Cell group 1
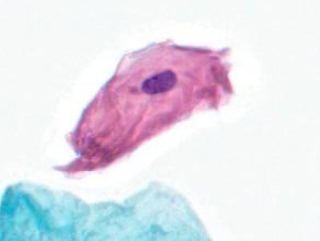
Papanicolaou-stained cervical cytology.
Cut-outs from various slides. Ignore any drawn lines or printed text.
This shows superficial squamous cell(s).
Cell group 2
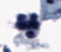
Interpretation: HSV-infected cell(s).
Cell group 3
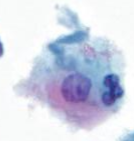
Intermediate squamous cell(s). Category: normal cellular component.
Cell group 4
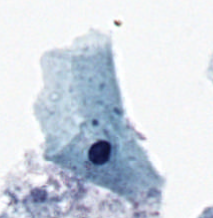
Intermediate squamous cell(s).
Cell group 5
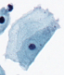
Seen here: intermediate squamous cell(s) (category: normal cellular component).